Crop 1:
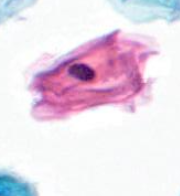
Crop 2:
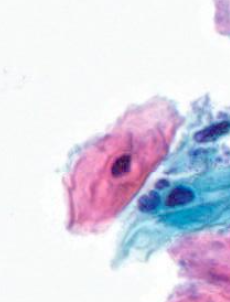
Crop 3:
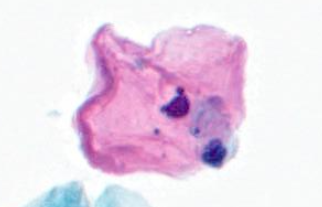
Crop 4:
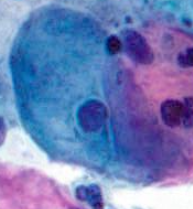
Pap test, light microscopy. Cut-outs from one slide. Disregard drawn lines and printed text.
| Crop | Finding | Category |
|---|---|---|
| 1 | superficial squamous cell(s) | normal cellular component |
| 2 | superficial squamous cell(s) | normal cellular component |
| 3 | superficial squamous cell(s) | normal cellular component |
| 4 | squamous metaplasia | non-neoplastic finding |